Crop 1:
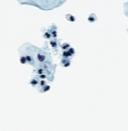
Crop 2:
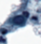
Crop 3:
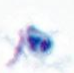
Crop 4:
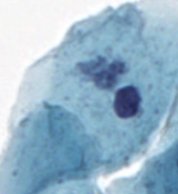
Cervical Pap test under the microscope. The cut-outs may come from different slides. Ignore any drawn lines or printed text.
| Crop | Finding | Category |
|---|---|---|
| 1 | neutrophil(s) | - |
| 2 | endocervical cells with repair | non-neoplastic finding |
| 3 | neutrophil(s) | - |
| 4 | intermediate squamous cell(s) | normal cellular component |